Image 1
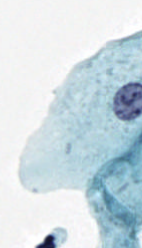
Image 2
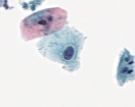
Papanicolaou-stained cervical cytology.
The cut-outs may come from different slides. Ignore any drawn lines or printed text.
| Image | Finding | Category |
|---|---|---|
| 1 | intermediate squamous cell(s) | normal cellular component |
| 2 | intermediate squamous cell(s) | normal cellular component |